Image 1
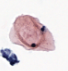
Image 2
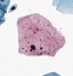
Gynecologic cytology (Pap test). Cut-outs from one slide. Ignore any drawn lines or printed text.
Image 1: superficial squamous cell(s)
Image 2: superficial squamous cell(s)